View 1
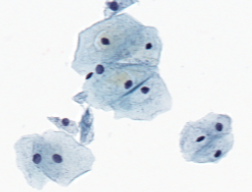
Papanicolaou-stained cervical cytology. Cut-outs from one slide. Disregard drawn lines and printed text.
Read as intermediate squamous cell(s).
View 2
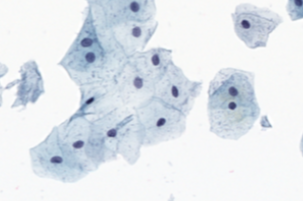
This shows intermediate squamous cell(s).
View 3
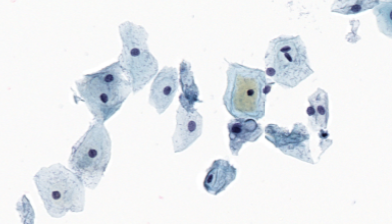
Interpretation: intermediate squamous cell(s).
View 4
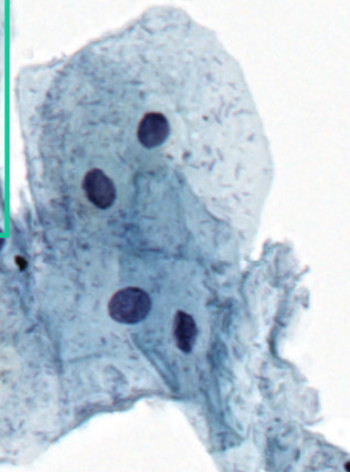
Intermediate squamous cell(s). Category: normal cellular component.
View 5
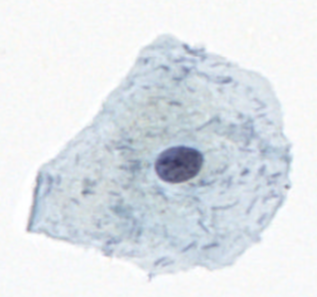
Read as intermediate squamous cell(s).